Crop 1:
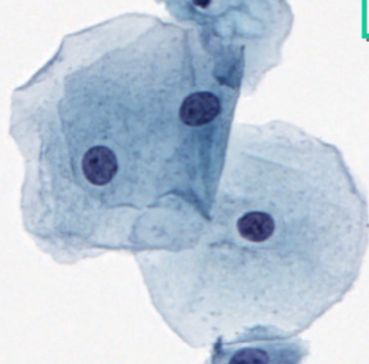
Cervical Pap test under the microscope.
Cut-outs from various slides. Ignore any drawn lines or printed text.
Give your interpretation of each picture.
Intermediate squamous cell(s).
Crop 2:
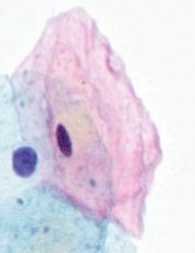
Superficial squamous cell(s).
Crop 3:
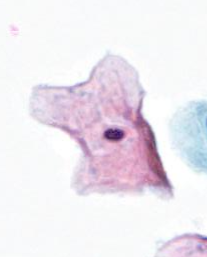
This shows superficial squamous cell(s).
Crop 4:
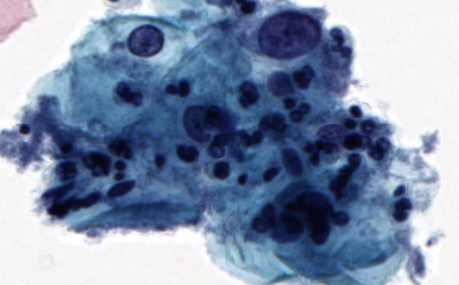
Read as high-grade squamous intraepithelial lesion (HSIL).
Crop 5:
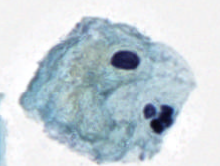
Superficial squamous cell(s). Category: normal cellular component.
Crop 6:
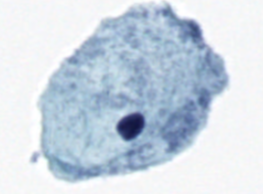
Interpretation: shift in flora suggestive of bacterial vaginosis.
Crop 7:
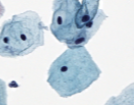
Read as intermediate squamous cell(s).
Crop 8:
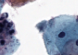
Seen here: Trichomonas vaginalis (category: organism).